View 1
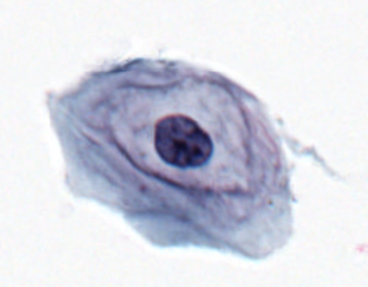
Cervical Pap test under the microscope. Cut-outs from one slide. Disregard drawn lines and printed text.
Finding: LSIL
Category: epithelial cell abnormality, squamous
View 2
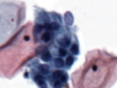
Finding: endocervical glandular cell(s)
Category: normal cellular component
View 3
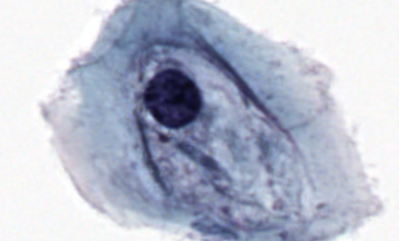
Finding: atypical squamous cells of undetermined significance (ASC-US)
Category: epithelial cell abnormality, squamous